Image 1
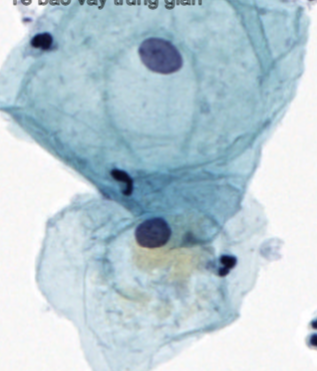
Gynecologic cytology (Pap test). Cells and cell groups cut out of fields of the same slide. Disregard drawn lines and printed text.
{"finding": "intermediate squamous cell(s)", "category": "normal cellular component"}
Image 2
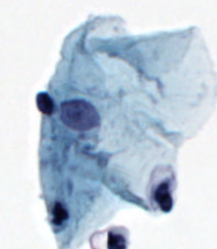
{"finding": "intermediate squamous cell(s)", "category": "normal cellular component"}
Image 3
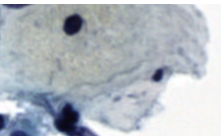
{"finding": "superficial squamous cell(s)", "category": "normal cellular component"}
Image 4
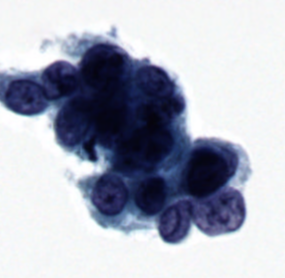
{"finding": "HSIL", "category": "epithelial cell abnormality, squamous"}
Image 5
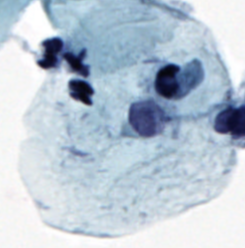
{"finding": "intermediate squamous cell(s)", "category": "normal cellular component"}